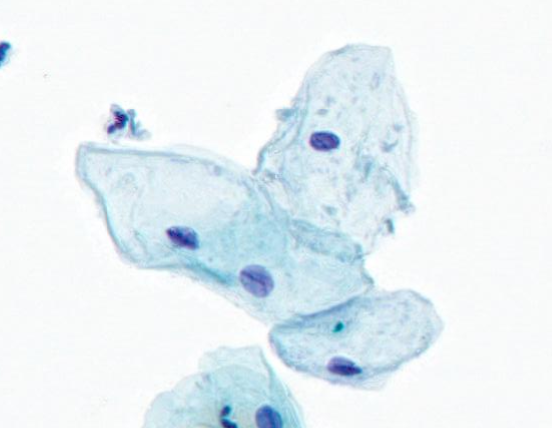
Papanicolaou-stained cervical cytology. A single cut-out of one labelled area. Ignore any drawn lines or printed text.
Intermediate squamous cell(s).